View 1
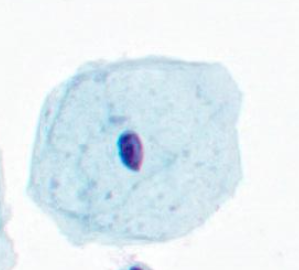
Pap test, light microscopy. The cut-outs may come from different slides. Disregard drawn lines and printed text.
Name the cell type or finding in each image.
Intermediate squamous cell(s). Category: normal cellular component.
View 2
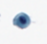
This shows squamous metaplasia.